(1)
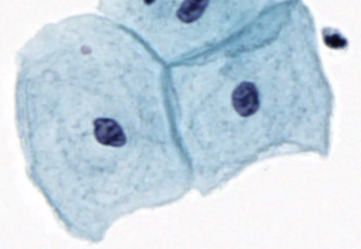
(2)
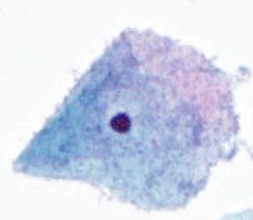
Papanicolaou-stained cervical cytology.
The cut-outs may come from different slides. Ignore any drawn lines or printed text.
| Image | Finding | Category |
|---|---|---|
| 1 | intermediate squamous cell(s) | normal cellular component |
| 2 | Gardnerella vaginalis | organism |